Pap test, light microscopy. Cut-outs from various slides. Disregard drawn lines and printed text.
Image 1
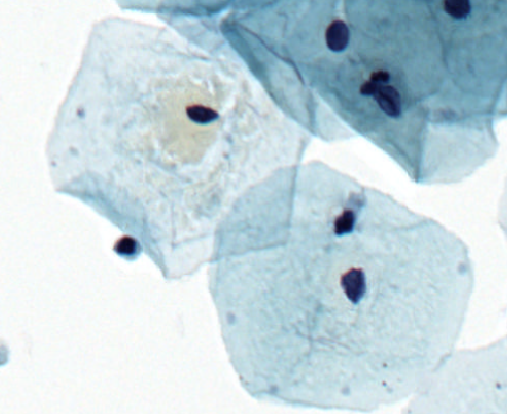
Finding: superficial squamous cell(s)
Category: normal cellular component
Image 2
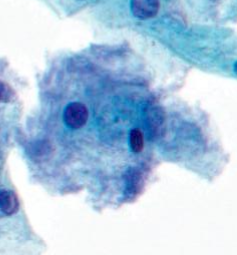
Finding: Gardnerella vaginalis
Category: organism
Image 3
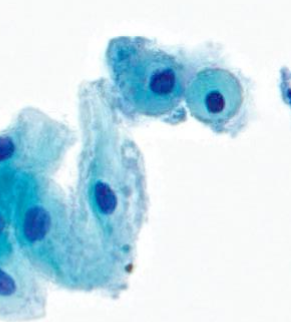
Finding: squamous metaplasia
Category: non-neoplastic finding